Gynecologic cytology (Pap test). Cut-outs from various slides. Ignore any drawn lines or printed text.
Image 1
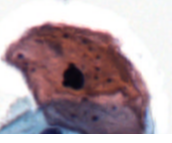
Finding: superficial squamous cell(s)
Category: normal cellular component
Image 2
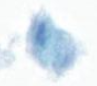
Finding: Trichomonas vaginalis
Category: organism
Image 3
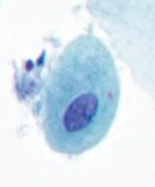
Finding: squamous metaplasia
Category: non-neoplastic finding